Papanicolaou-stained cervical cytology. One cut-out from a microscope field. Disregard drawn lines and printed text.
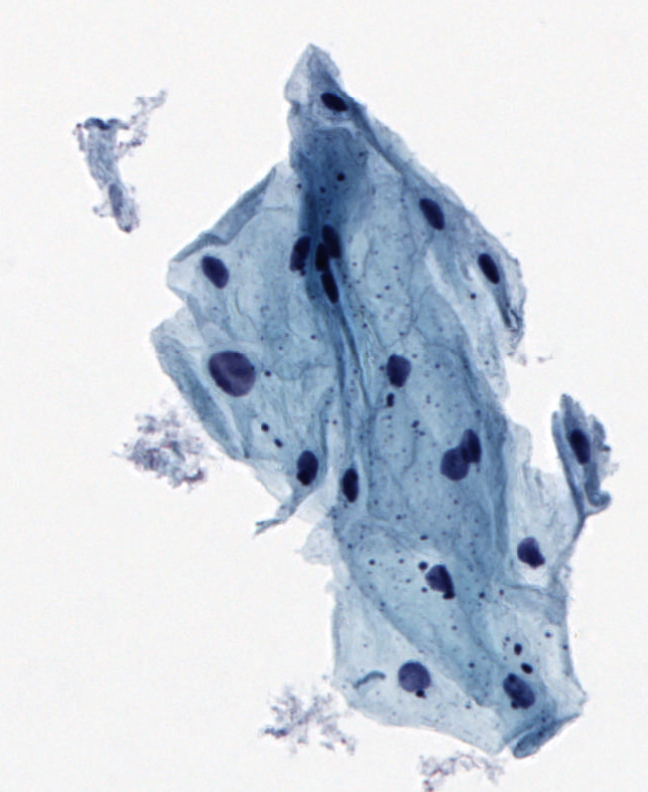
The finding here is intermediate squamous cell(s).